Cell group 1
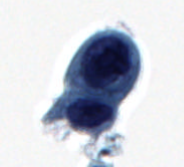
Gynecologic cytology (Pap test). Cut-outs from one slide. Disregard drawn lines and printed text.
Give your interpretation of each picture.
This shows HSIL.
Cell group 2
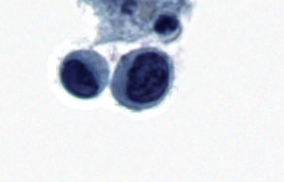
HSIL.
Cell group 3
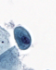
The finding here is squamous metaplasia.